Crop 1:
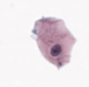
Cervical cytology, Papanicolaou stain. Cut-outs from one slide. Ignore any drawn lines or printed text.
Seen here: keratotic change (category: non-neoplastic finding).
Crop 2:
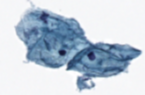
Read as superficial squamous cell(s).
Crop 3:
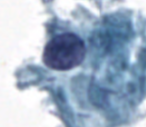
Seen here: atypical squamous cells of undetermined significance (ASC-US) (category: epithelial cell abnormality, squamous).
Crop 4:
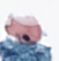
Read as keratotic change.
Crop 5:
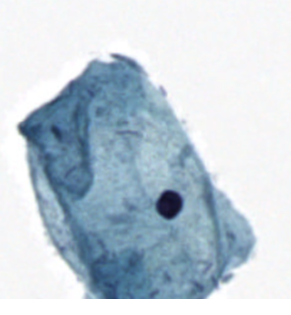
Interpretation: superficial squamous cell(s).
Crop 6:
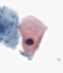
Read as keratotic change.
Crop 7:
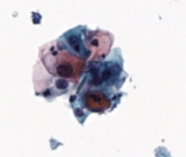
Seen here: atypical squamous cells of undetermined significance (ASC-US) (category: epithelial cell abnormality, squamous).
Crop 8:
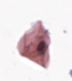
Read as keratotic change.